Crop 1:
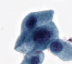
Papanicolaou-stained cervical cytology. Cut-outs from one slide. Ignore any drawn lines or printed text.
The finding here is squamous metaplasia.
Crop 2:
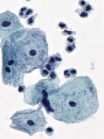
This shows intermediate squamous cell(s).
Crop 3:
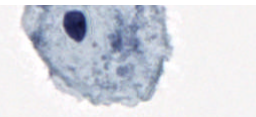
The finding here is intermediate squamous cell(s).
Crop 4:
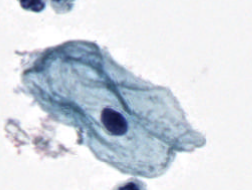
This shows intermediate squamous cell(s).
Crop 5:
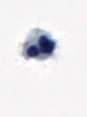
This shows polymorphonuclear neutrophil(s).